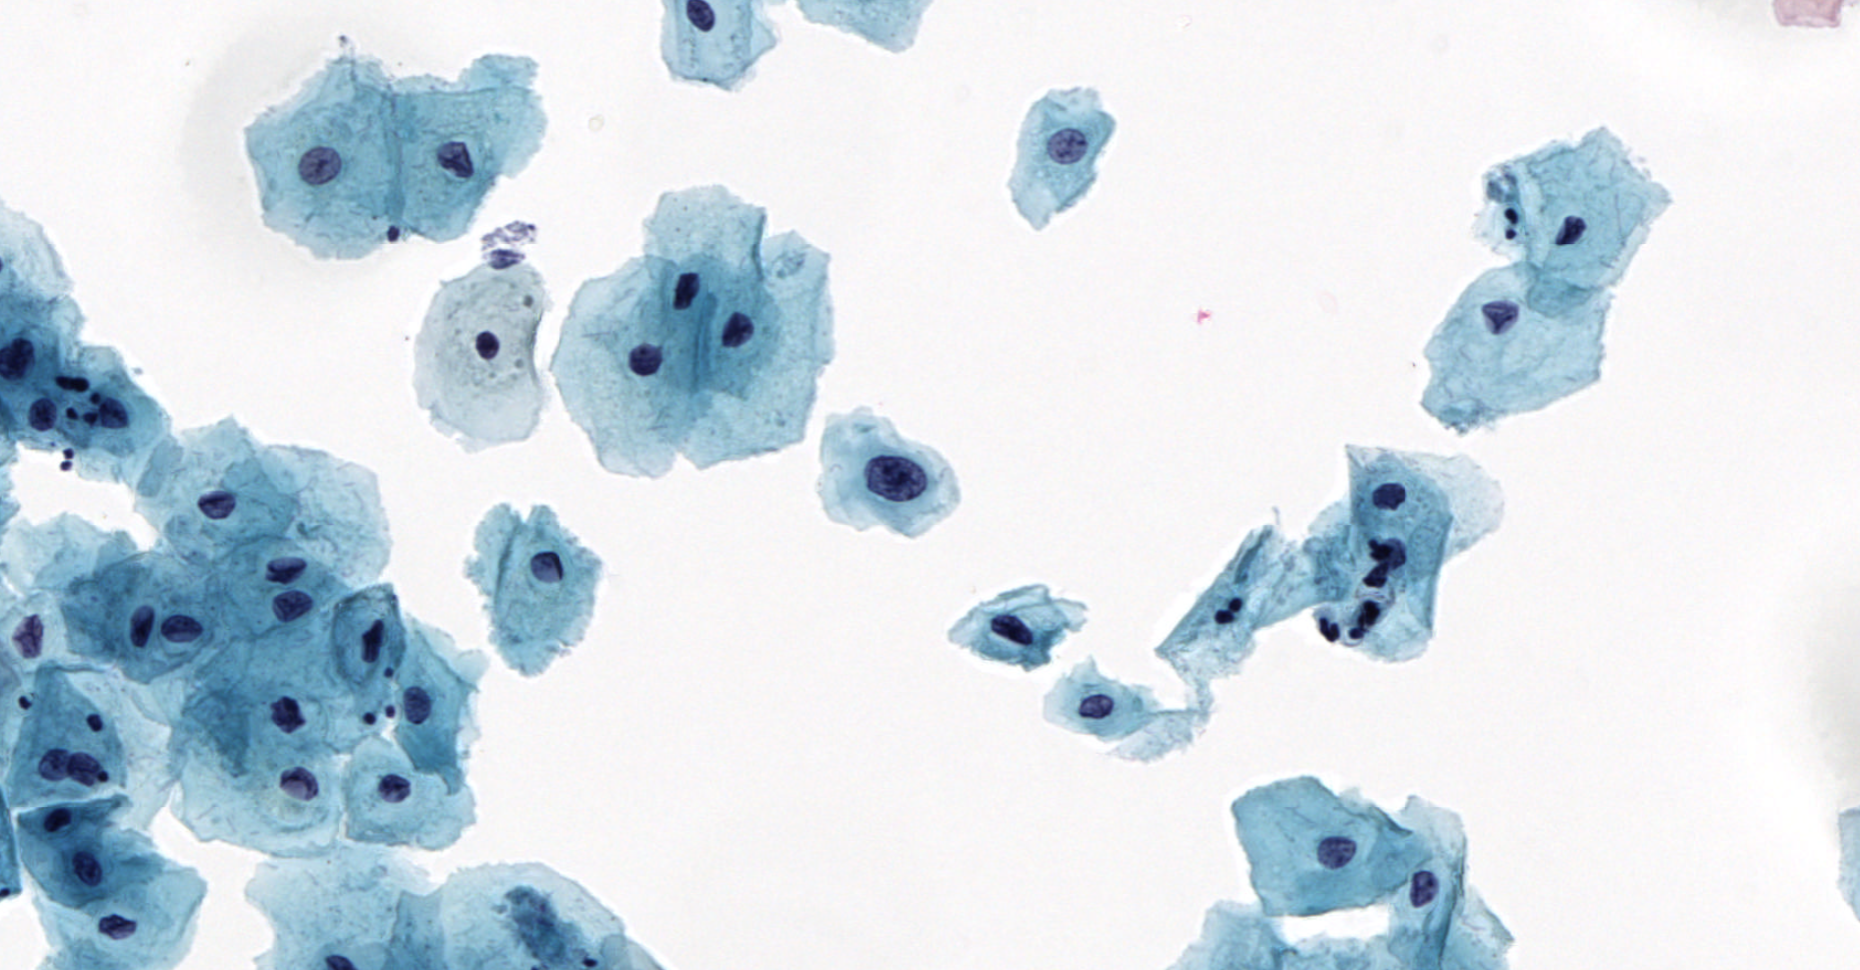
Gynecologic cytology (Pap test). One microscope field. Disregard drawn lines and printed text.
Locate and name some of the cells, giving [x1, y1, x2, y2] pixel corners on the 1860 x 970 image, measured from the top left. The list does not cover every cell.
Intermediate squamous cell(s) at [0, 442, 343, 792]
Superficial squamous cell(s) at [345, 222, 594, 484]
Atypical squamous cells of undetermined significance (ASC-US) at [793, 392, 970, 565]
Squamous cell(s) with repair at [918, 47, 1171, 246]
Intermediate squamous cell(s) at [1156, 759, 1521, 960]
Intermediate squamous cell(s) at [1364, 226, 1711, 475]